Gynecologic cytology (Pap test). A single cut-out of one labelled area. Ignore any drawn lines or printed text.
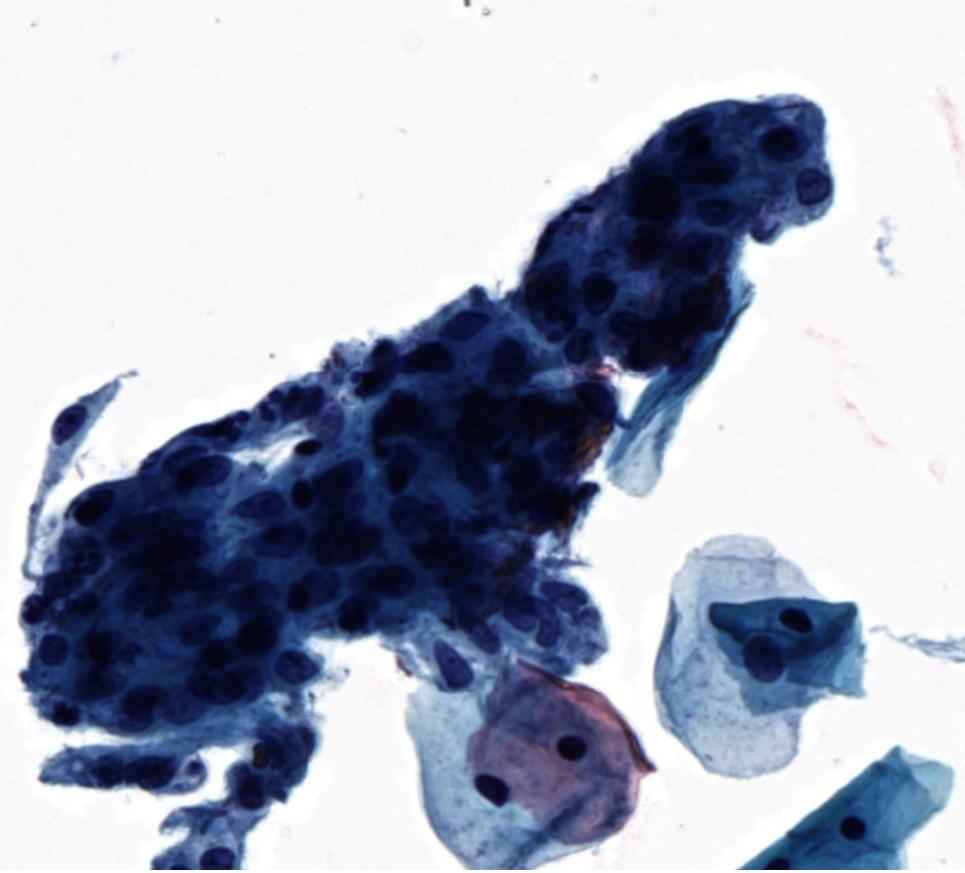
Finding: endocervical cell(s)
Category: normal cellular component